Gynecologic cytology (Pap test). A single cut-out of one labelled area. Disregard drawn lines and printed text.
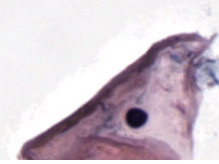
Read as superficial squamous cell(s).